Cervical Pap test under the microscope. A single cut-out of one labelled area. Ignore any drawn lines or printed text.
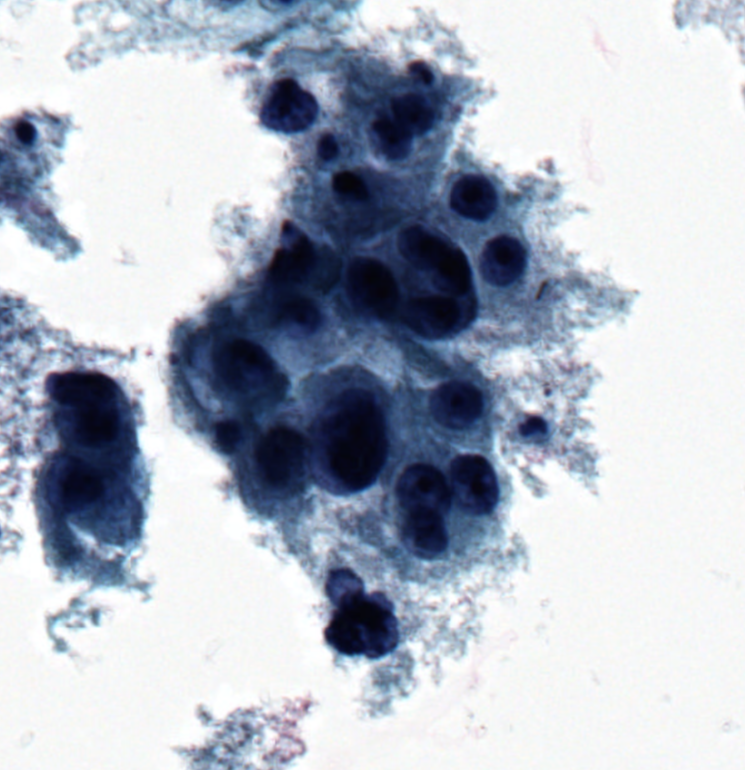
Seen here: atypical glandular cells, not otherwise specified (AGC-NOS) (category: epithelial cell abnormality, glandular).